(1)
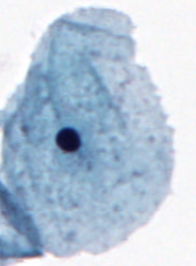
Gynecologic cytology (Pap test).
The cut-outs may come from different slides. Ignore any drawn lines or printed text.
The finding here is superficial squamous cell(s).
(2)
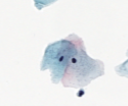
Read as superficial squamous cell(s).
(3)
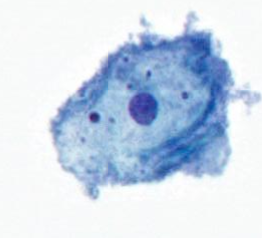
Interpretation: Gardnerella vaginalis.
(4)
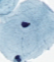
Superficial squamous cell(s).